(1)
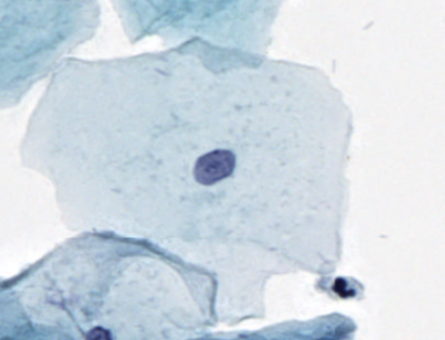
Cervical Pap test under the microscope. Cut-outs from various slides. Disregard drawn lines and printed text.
The finding here is intermediate squamous cell(s).
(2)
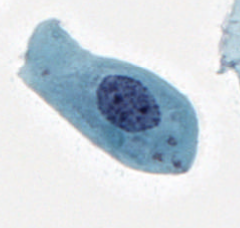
Read as atypical squamous cells of undetermined significance (ASC-US).
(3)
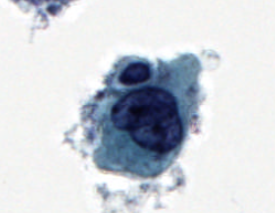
Seen here: high-grade squamous intraepithelial lesion (HSIL) (category: epithelial cell abnormality, squamous).
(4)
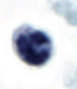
Interpretation: neutrophil(s).
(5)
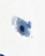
The finding here is squamous metaplasia.
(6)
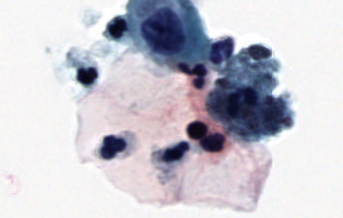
Read as superficial squamous cell(s).
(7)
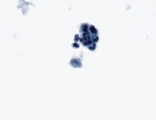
The finding here is Trichomonas vaginalis.
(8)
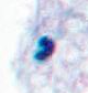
Interpretation: neutrophil(s).